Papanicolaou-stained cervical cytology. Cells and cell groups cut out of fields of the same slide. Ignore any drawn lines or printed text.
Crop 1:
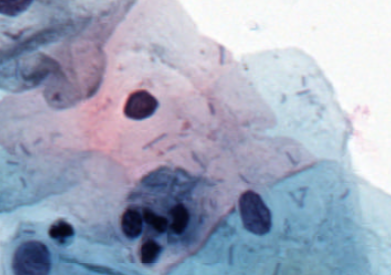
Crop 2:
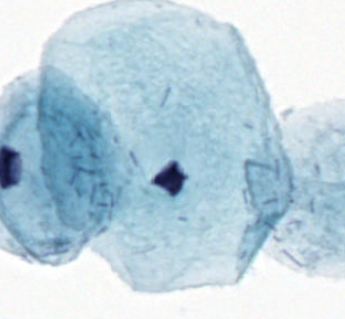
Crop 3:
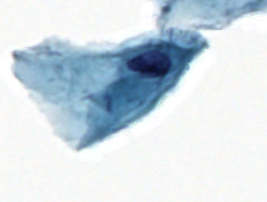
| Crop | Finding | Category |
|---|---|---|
| 1 | intermediate squamous cell(s) | normal cellular component |
| 2 | superficial squamous cell(s) | normal cellular component |
| 3 | intermediate squamous cell(s) | normal cellular component |